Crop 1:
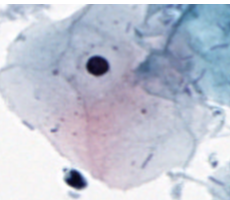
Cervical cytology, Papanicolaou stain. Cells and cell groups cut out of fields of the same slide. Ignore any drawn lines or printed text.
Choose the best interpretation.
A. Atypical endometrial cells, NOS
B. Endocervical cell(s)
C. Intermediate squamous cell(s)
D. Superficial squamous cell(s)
D. Superficial squamous cell(s)
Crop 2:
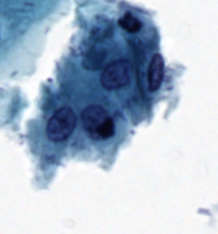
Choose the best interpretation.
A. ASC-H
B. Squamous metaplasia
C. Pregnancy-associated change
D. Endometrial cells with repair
B. Squamous metaplasia